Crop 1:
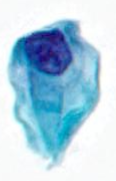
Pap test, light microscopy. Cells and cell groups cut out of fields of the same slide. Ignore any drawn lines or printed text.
This shows LSIL.
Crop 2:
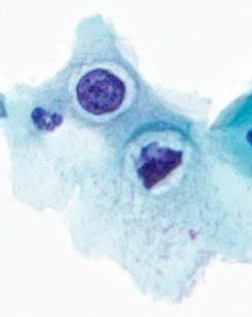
LSIL.
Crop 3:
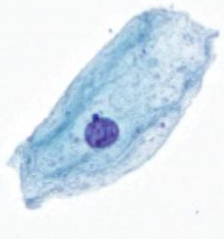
Intermediate squamous cell(s).
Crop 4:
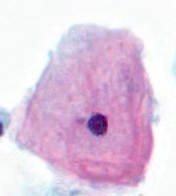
Read as superficial squamous cell(s).
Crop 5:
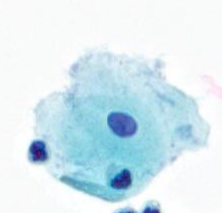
Read as intermediate squamous cell(s).
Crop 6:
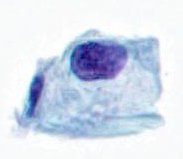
This shows LSIL.